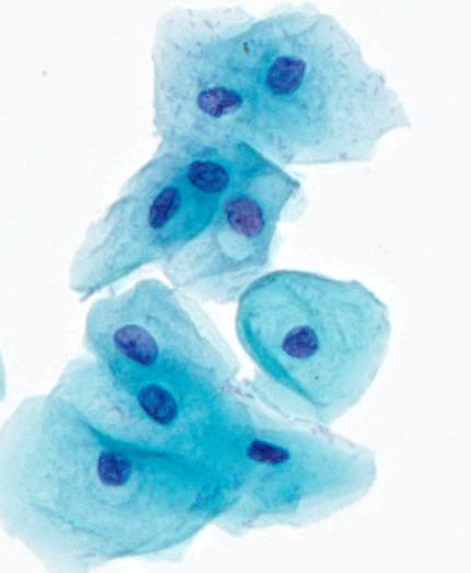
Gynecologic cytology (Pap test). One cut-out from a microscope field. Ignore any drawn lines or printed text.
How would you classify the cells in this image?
Read as intermediate squamous cell(s).